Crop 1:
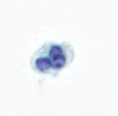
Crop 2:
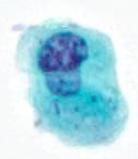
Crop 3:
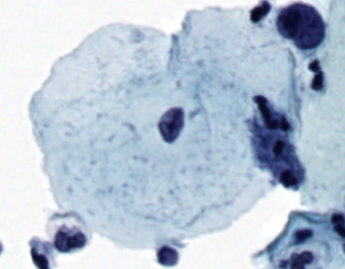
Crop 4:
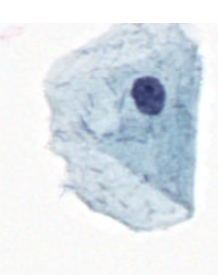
Papanicolaou-stained cervical cytology.
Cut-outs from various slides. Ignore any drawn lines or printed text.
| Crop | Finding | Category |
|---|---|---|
| 1 | neutrophil(s) | - |
| 2 | ASC-H | epithelial cell abnormality, squamous |
| 3 | intermediate squamous cell(s) | normal cellular component |
| 4 | intermediate squamous cell(s) | normal cellular component |